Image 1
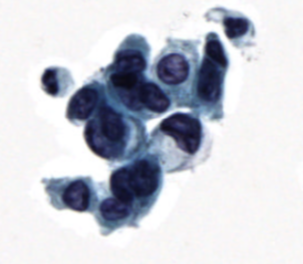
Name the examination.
Cervical cytology, Papanicolaou stain.
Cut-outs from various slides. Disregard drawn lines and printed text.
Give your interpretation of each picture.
This shows HSIL.
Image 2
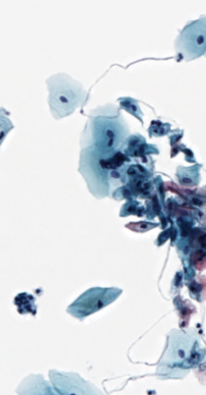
Seen here: fungal organisms morphologically consistent with Candida spp. (category: organism).
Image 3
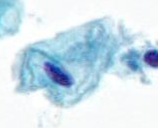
Intermediate squamous cell(s). Category: normal cellular component.
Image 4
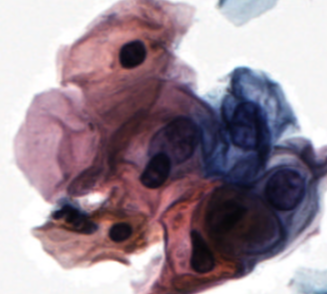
This shows LSIL.
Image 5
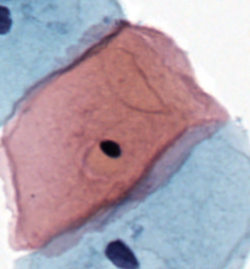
This shows superficial squamous cell(s).